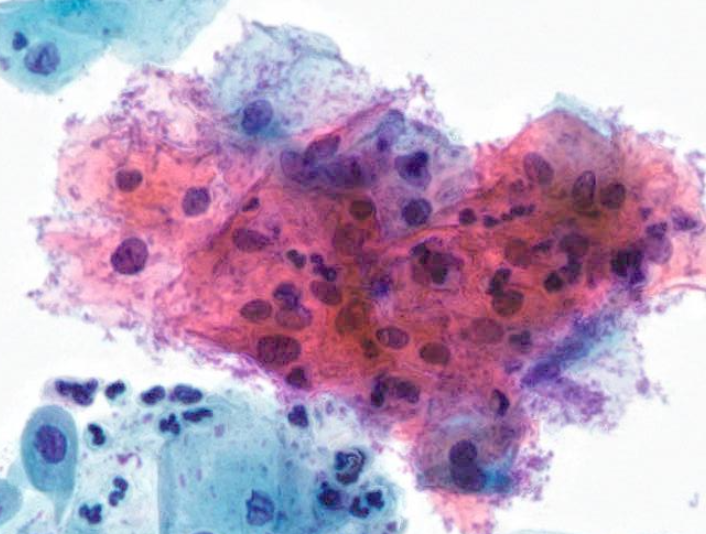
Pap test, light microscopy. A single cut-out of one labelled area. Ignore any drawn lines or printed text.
The finding here is keratotic change.